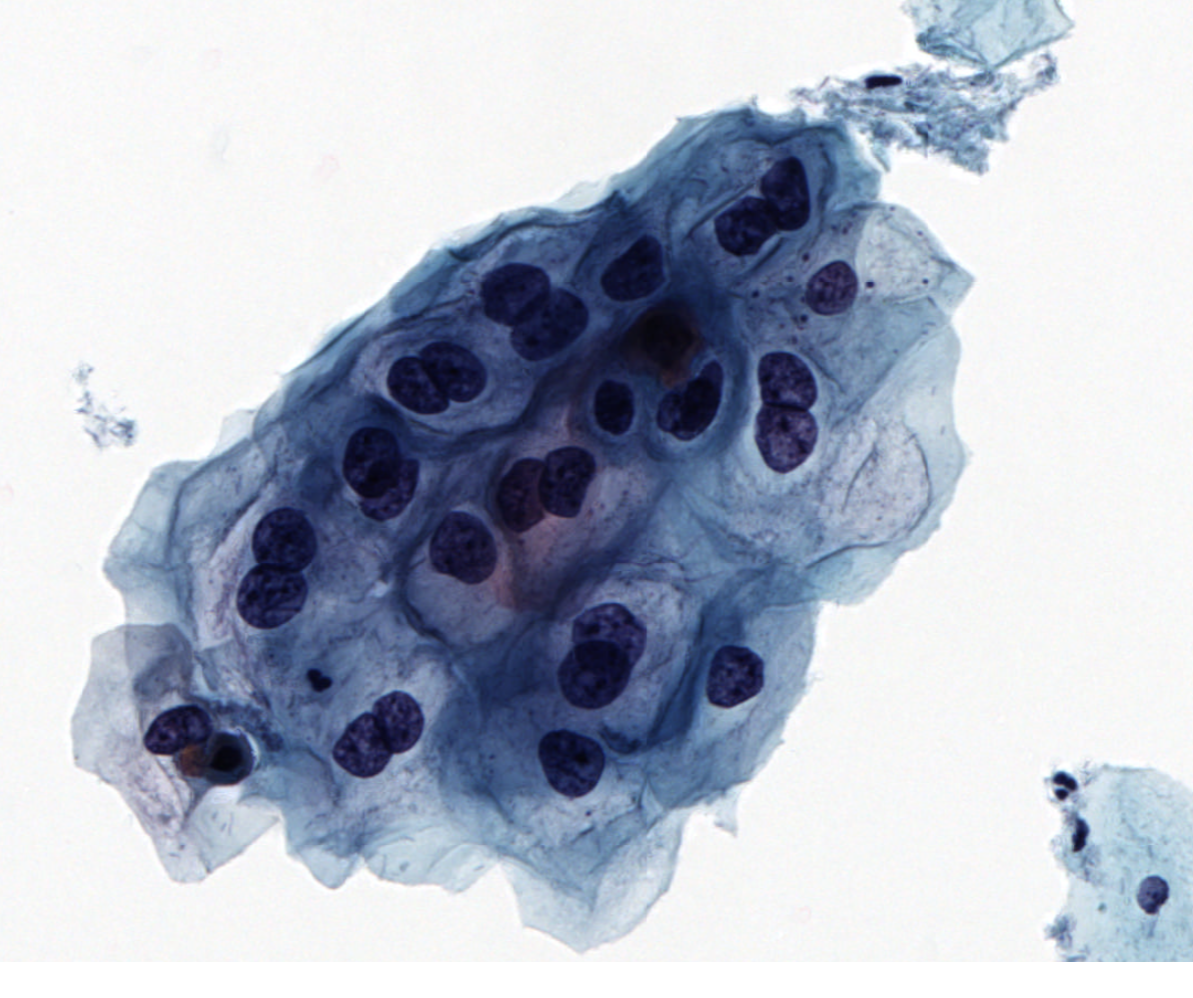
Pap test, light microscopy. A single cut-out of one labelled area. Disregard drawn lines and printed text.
Finding: low-grade squamous intraepithelial lesion (LSIL)
Category: epithelial cell abnormality, squamous